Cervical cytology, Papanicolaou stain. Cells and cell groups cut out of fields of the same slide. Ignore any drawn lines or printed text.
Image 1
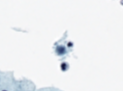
This shows Trichomonas vaginalis.
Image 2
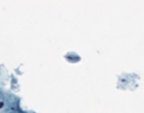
This shows Trichomonas vaginalis.
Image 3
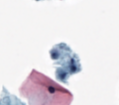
The finding here is Trichomonas vaginalis.